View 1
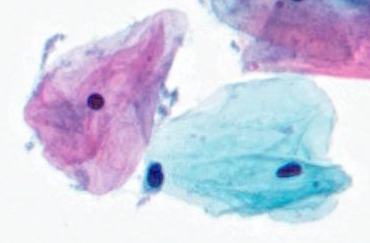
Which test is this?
Gynecologic cytology (Pap test).
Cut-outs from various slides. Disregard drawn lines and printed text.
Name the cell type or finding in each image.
This shows superficial squamous cell(s).
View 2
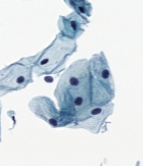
Interpretation: intermediate squamous cell(s).
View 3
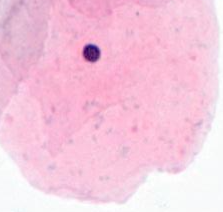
Seen here: superficial squamous cell(s) (category: normal cellular component).
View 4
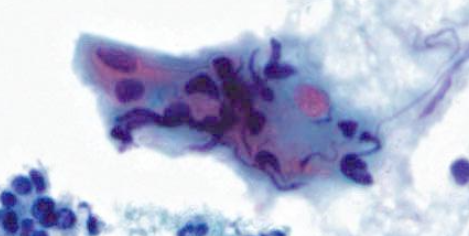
Keratotic change.
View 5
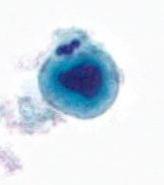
Read as atypical squamous cells, cannot exclude HSIL (ASC-H).
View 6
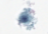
The finding here is Trichomonas vaginalis.
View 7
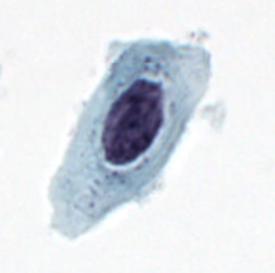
Read as low-grade squamous intraepithelial lesion (LSIL).
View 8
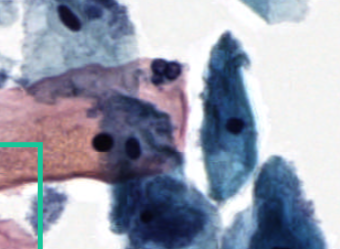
The finding here is superficial squamous cell(s).